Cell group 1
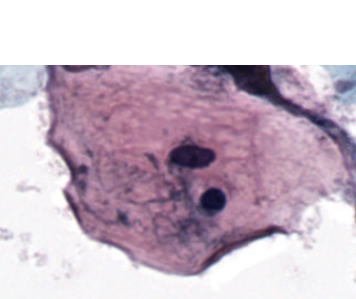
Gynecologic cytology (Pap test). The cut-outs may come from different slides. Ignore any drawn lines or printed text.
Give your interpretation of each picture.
Read as intermediate squamous cell(s).
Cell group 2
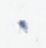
Trichomonas vaginalis.
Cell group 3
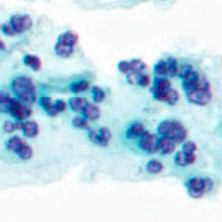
This shows polymorphonuclear neutrophil(s).
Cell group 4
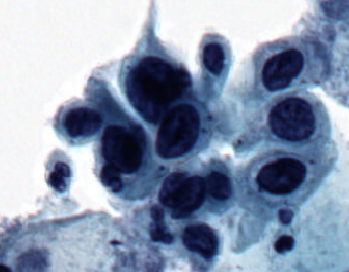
HSIL. Category: epithelial cell abnormality, squamous.
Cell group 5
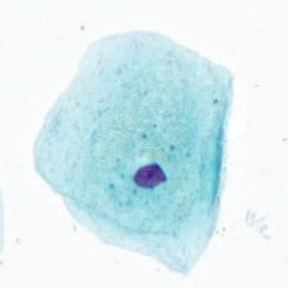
Superficial squamous cell(s).
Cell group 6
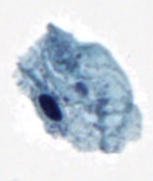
This shows intermediate squamous cell(s).
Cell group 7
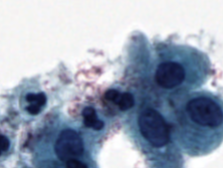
Parabasal cell(s). Category: normal cellular component.
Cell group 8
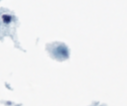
This shows Trichomonas vaginalis.